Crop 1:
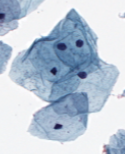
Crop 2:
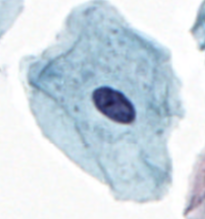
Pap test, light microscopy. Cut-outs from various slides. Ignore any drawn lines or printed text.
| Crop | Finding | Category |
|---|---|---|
| 1 | intermediate squamous cell(s) | normal cellular component |
| 2 | intermediate squamous cell(s) | normal cellular component |